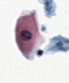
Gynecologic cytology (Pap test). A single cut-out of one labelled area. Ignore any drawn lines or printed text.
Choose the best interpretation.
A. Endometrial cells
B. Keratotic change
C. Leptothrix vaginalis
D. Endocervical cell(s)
B. Keratotic change